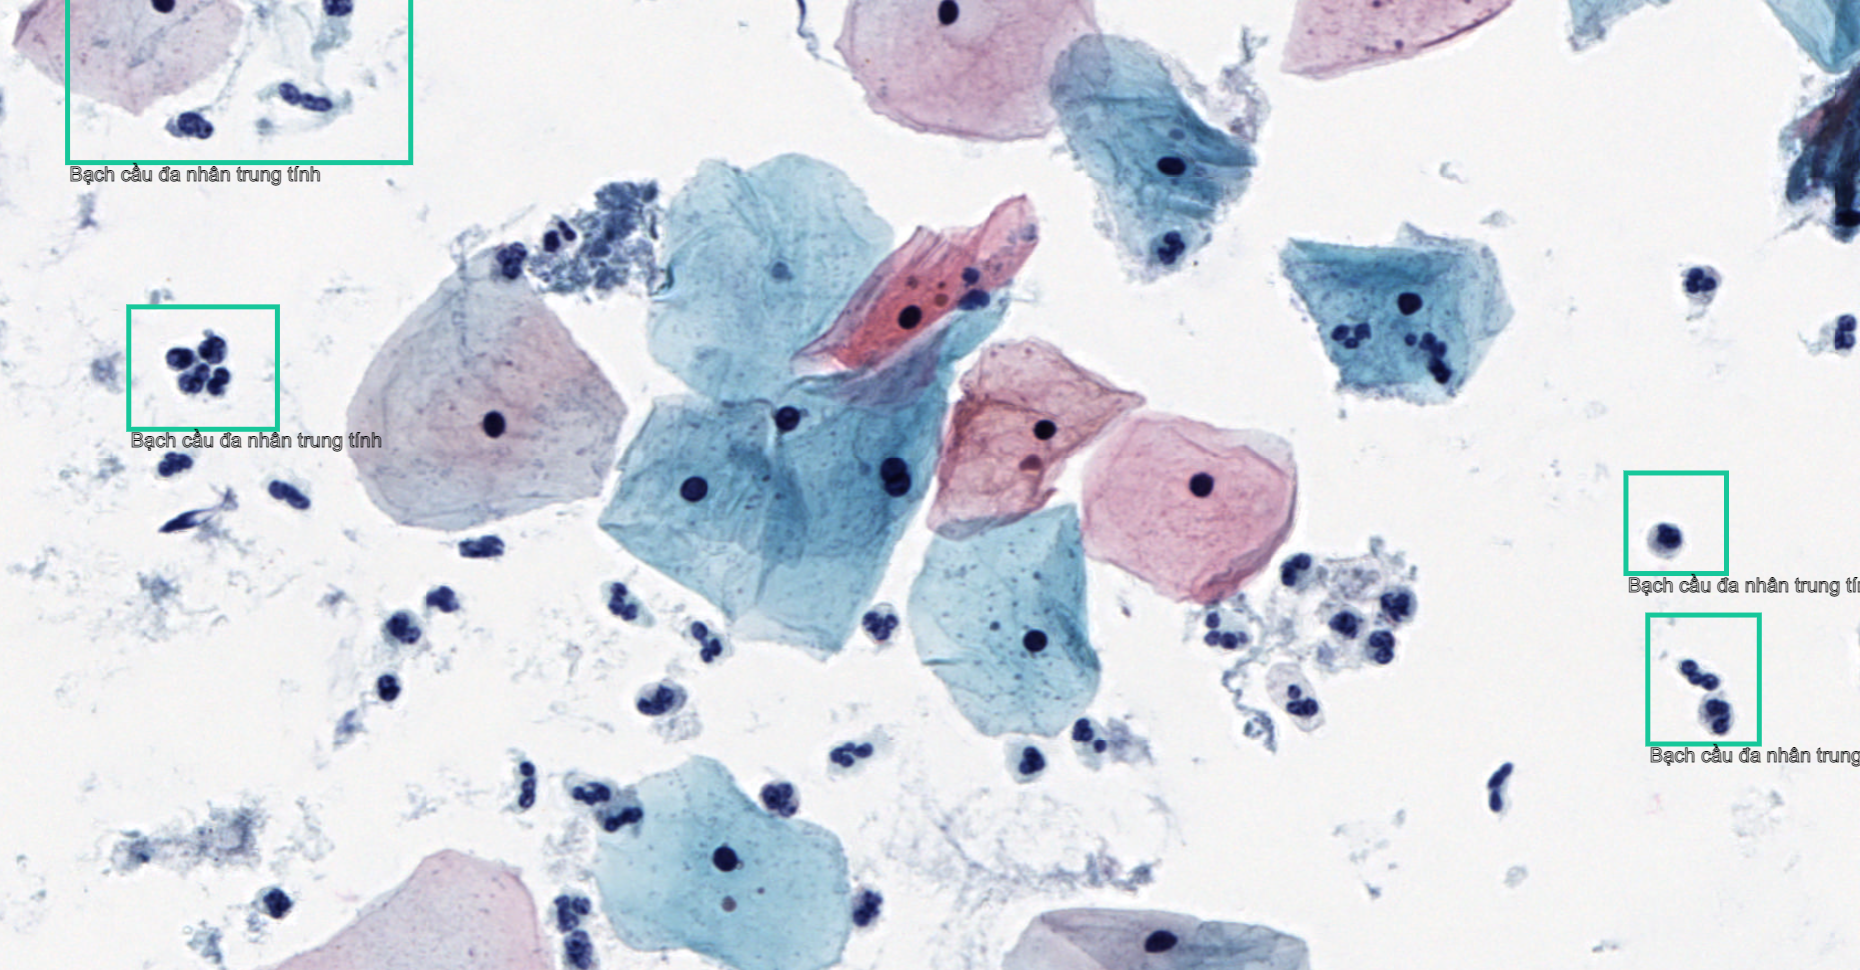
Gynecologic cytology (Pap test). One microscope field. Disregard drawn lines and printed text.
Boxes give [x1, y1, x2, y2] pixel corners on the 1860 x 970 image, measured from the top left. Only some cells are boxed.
Polymorphonuclear neutrophil(s) at [68, 0, 411, 163]
Polymorphonuclear neutrophil(s) at [111, 429, 343, 534]
Polymorphonuclear neutrophil(s) at [129, 307, 277, 429]
Polymorphonuclear neutrophil(s) at [229, 847, 343, 947]
Polymorphonuclear neutrophil(s) at [310, 530, 533, 729]
Polymorphonuclear neutrophil(s) at [435, 182, 572, 311]
Polymorphonuclear neutrophil(s) at [494, 718, 695, 851]
Polymorphonuclear neutrophil(s) at [524, 875, 658, 970]
Polymorphonuclear neutrophil(s) at [581, 567, 756, 753]
Polymorphonuclear neutrophil(s) at [743, 700, 889, 823]
Polymorphonuclear neutrophil(s) at [977, 702, 1136, 803]
Polymorphonuclear neutrophil(s) at [1147, 213, 1248, 311]
Polymorphonuclear neutrophil(s) at [1239, 495, 1493, 764]
Polymorphonuclear neutrophil(s) at [1626, 473, 1727, 574]
Polymorphonuclear neutrophil(s) at [1648, 615, 1759, 744]
Polymorphonuclear neutrophil(s) at [1674, 226, 1764, 322]
Polymorphonuclear neutrophil(s) at [1792, 274, 1860, 396]